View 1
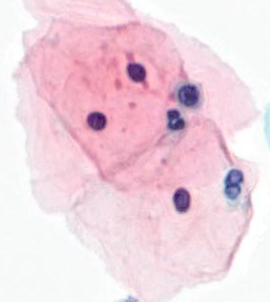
Pap test, light microscopy.
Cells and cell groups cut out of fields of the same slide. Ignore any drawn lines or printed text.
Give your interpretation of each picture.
This shows superficial squamous cell(s).
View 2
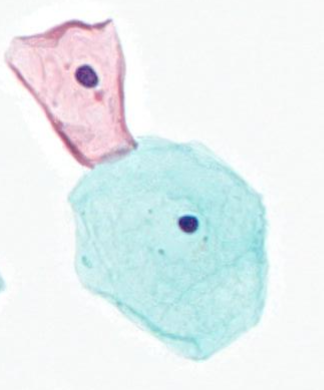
Superficial squamous cell(s). Category: normal cellular component.
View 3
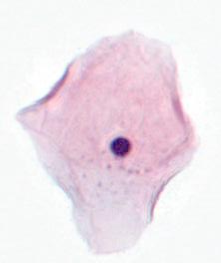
Seen here: superficial squamous cell(s) (category: normal cellular component).
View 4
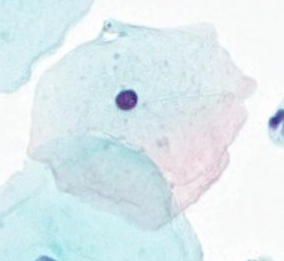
This shows superficial squamous cell(s).
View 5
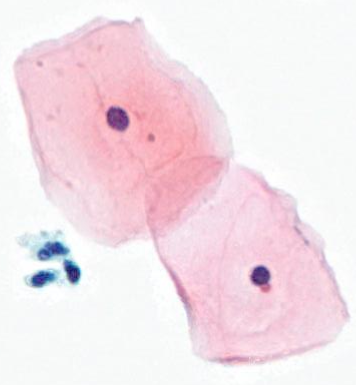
Superficial squamous cell(s). Category: normal cellular component.
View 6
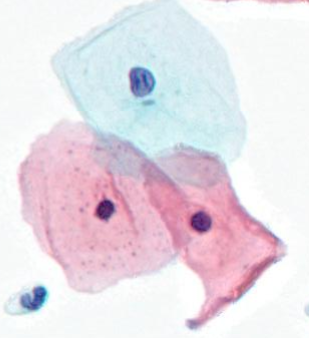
Interpretation: superficial squamous cell(s).
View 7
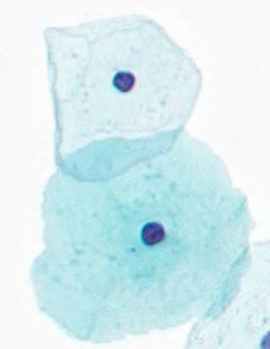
Read as superficial squamous cell(s).
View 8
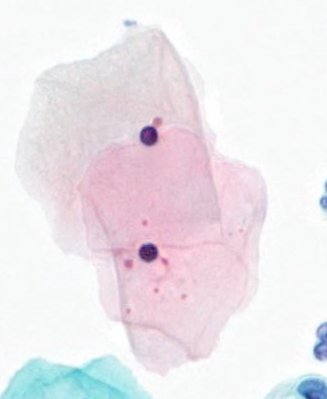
This shows superficial squamous cell(s).